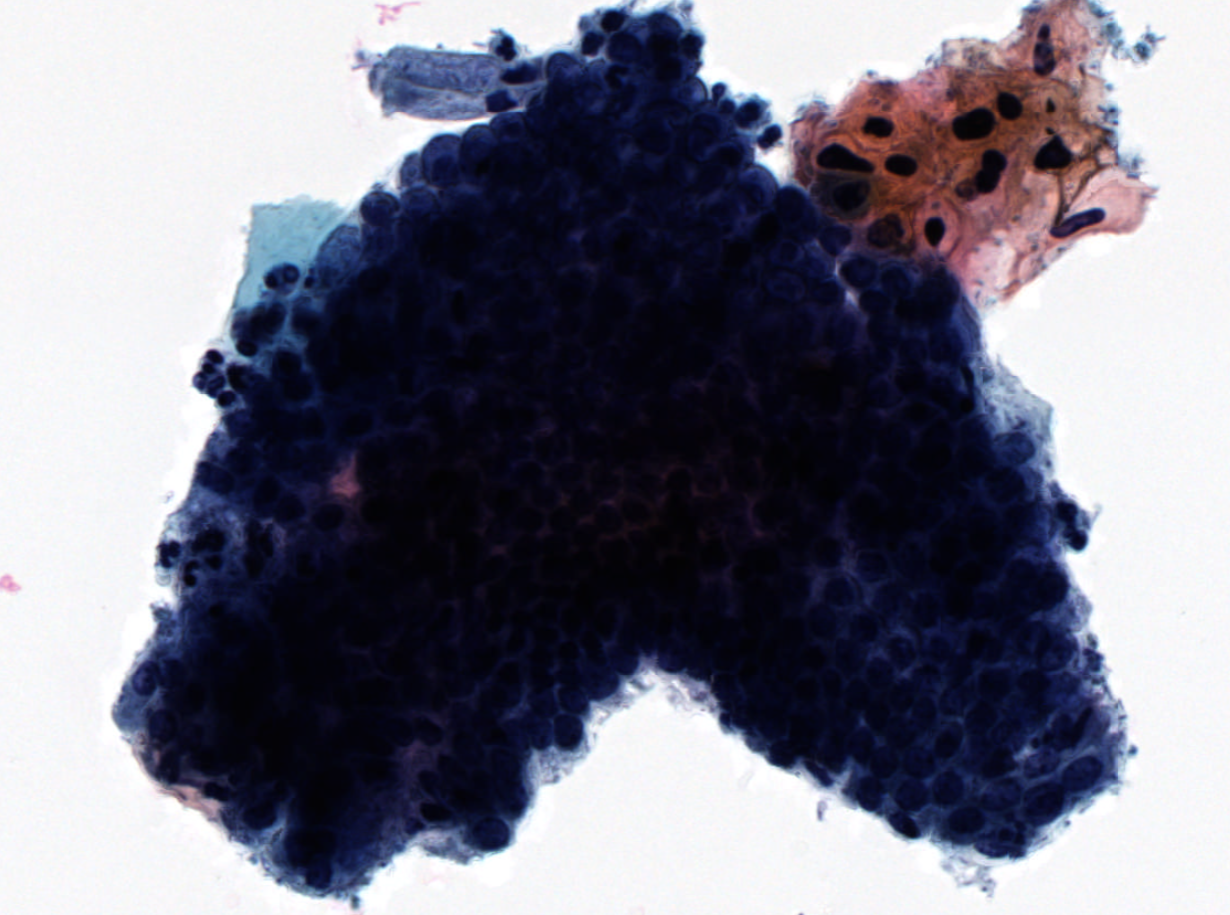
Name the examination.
Papanicolaou-stained cervical cytology.
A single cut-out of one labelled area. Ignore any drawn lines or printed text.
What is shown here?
This shows endocervical cell(s).